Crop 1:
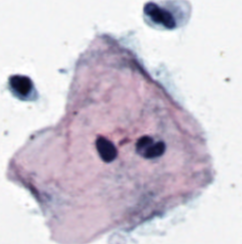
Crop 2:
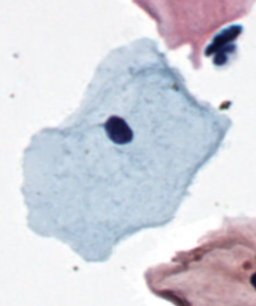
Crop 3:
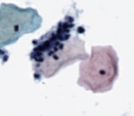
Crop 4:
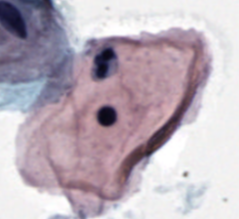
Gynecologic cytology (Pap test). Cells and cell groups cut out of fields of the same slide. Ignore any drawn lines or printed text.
Crop 1: superficial squamous cell(s)
Crop 2: superficial squamous cell(s)
Crop 3: endocervical cell(s)
Crop 4: superficial squamous cell(s)